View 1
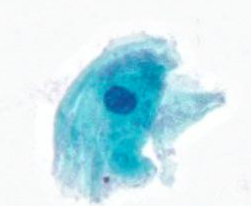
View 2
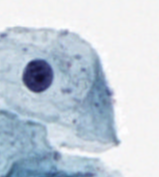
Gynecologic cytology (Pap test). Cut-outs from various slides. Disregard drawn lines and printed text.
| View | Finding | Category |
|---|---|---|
| 1 | intermediate squamous cell(s) | normal cellular component |
| 2 | intermediate squamous cell(s) | normal cellular component |